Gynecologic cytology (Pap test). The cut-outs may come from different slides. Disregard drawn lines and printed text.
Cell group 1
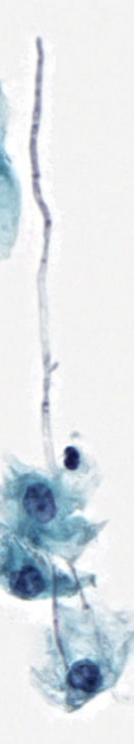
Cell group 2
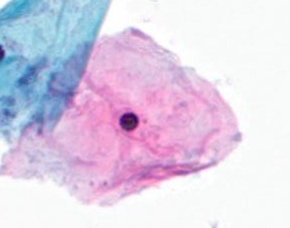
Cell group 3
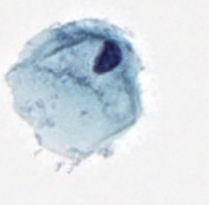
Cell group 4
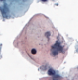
Cell group 1: Candida spp.
Cell group 2: superficial squamous cell(s)
Cell group 3: intermediate squamous cell(s)
Cell group 4: superficial squamous cell(s)